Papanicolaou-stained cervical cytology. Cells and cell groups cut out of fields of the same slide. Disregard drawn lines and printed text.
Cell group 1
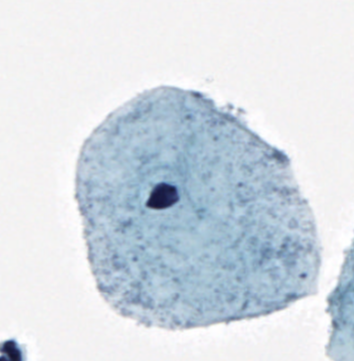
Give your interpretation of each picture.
Superficial squamous cell(s). Category: normal cellular component.
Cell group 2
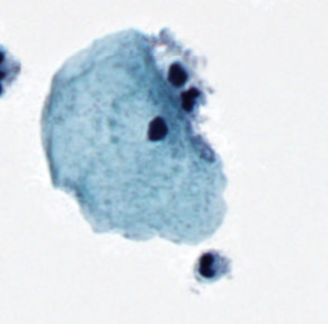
The finding here is superficial squamous cell(s).
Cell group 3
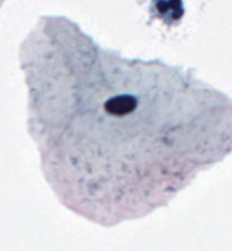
The finding here is superficial squamous cell(s).
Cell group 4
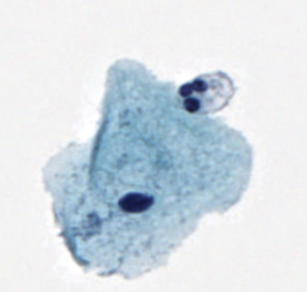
Superficial squamous cell(s). Category: normal cellular component.